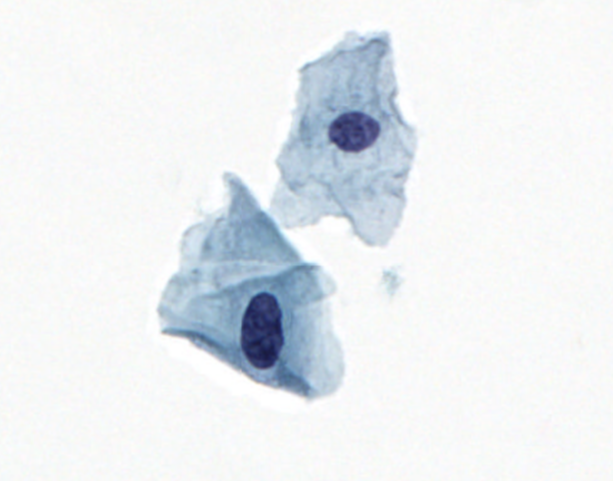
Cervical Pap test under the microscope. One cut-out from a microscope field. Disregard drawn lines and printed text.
Intermediate squamous cell(s).